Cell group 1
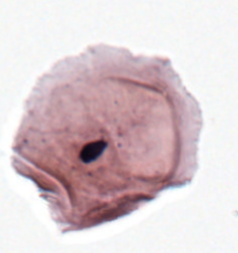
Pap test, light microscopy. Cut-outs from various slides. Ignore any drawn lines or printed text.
This shows superficial squamous cell(s).
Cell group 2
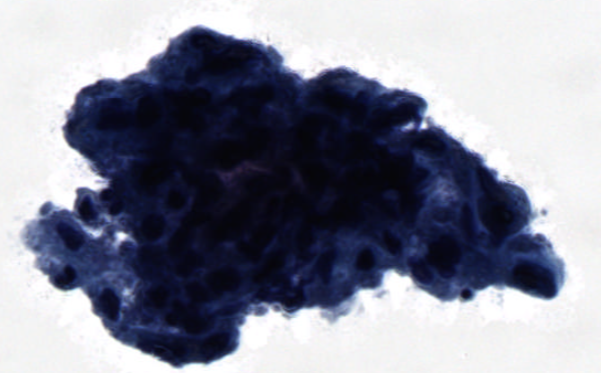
The finding here is parabasal cell(s).
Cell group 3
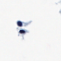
Interpretation: neutrophil(s).
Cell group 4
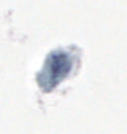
Trichomonas vaginalis. Category: organism.
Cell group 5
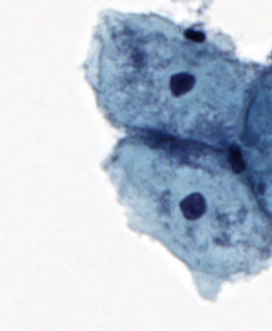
This shows intermediate squamous cell(s).
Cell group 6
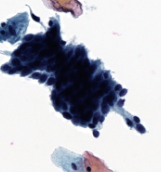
The finding here is high-grade squamous intraepithelial lesion (HSIL).